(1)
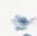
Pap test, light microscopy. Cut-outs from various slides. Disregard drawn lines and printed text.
{"finding": "Trichomonas vaginalis", "category": "organism"}
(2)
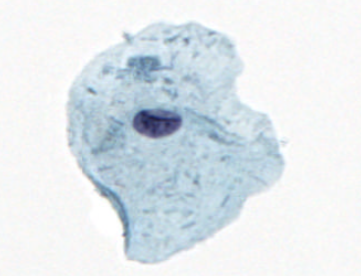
{"finding": "intermediate squamous cell(s)", "category": "normal cellular component"}
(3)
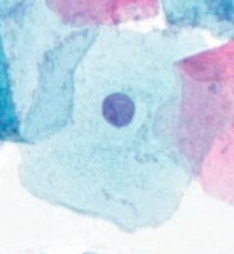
{"finding": "intermediate squamous cell(s)", "category": "normal cellular component"}
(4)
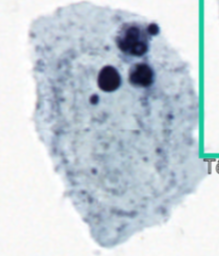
{"finding": "superficial squamous cell(s)", "category": "normal cellular component"}